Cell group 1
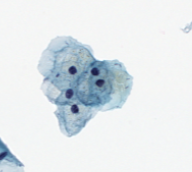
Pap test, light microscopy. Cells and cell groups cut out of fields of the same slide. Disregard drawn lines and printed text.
Intermediate squamous cell(s). Category: normal cellular component.
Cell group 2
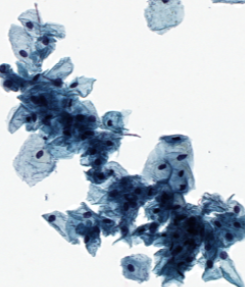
Candida spp.
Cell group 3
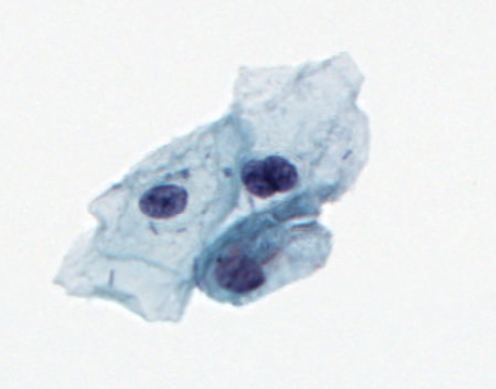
Intermediate squamous cell(s). Category: normal cellular component.
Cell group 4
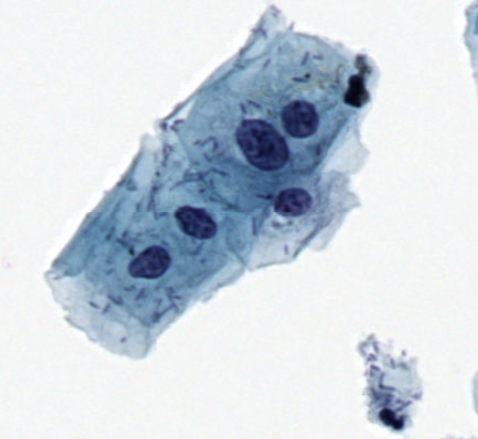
Read as intermediate squamous cell(s).
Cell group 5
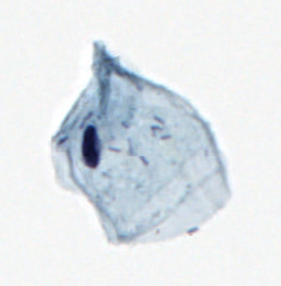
This shows intermediate squamous cell(s).